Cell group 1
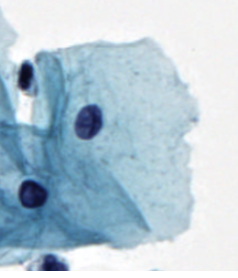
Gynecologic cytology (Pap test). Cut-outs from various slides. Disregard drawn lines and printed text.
Intermediate squamous cell(s).
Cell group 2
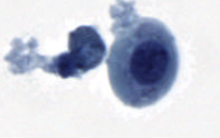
Read as parabasal cell(s).
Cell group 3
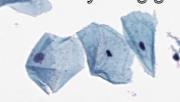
Read as intermediate squamous cell(s).
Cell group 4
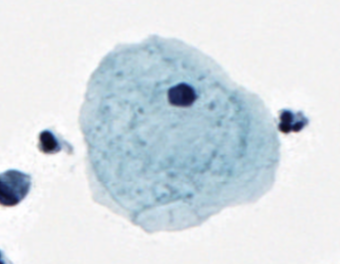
The finding here is superficial squamous cell(s).